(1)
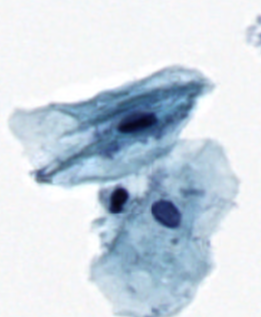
Papanicolaou-stained cervical cytology.
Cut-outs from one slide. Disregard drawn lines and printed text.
The finding here is superficial squamous cell(s).
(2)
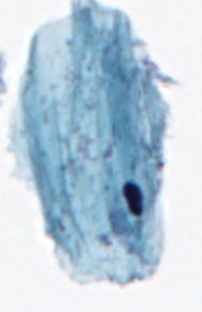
This shows superficial squamous cell(s).
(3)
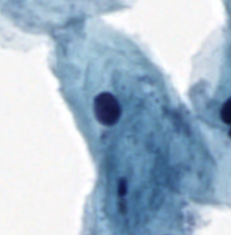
Seen here: superficial squamous cell(s) (category: normal cellular component).
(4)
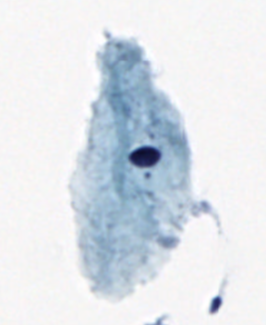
Superficial squamous cell(s). Category: normal cellular component.
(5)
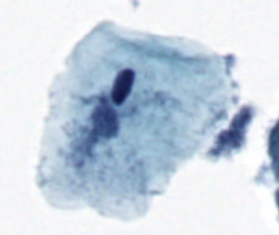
Superficial squamous cell(s). Category: normal cellular component.
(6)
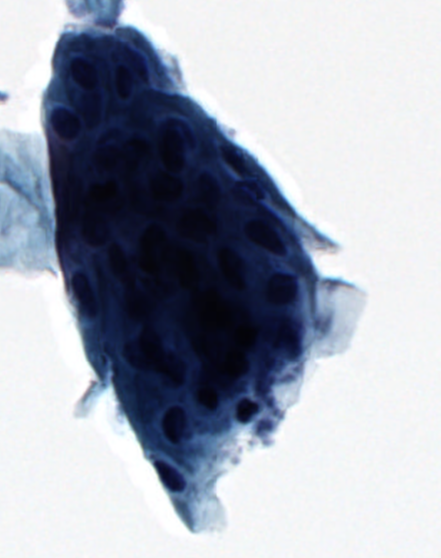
Squamous metaplasia.
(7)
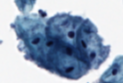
Gardnerella vaginalis (shift in flora suggestive of bacterial vaginosis). Category: organism.
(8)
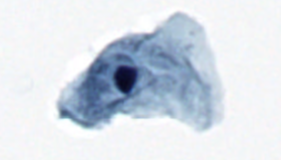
Read as Gardnerella vaginalis (shift in flora suggestive of bacterial vaginosis).